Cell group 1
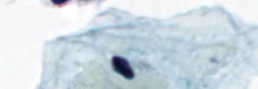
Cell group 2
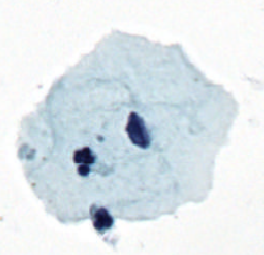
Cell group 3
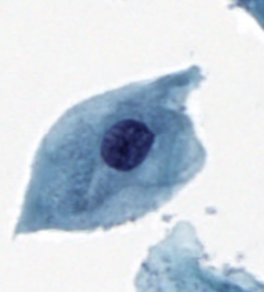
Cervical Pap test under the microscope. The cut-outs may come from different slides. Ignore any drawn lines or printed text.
Cell group 1: superficial squamous cell(s)
Cell group 2: intermediate squamous cell(s)
Cell group 3: ASC-US